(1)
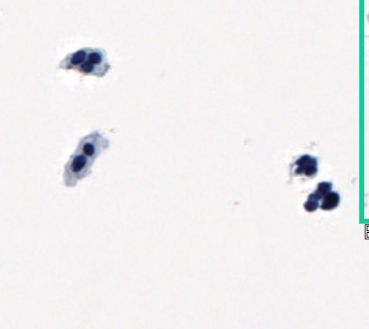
Papanicolaou-stained cervical cytology.
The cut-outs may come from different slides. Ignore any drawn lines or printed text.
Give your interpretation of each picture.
This shows polymorphonuclear neutrophil(s).
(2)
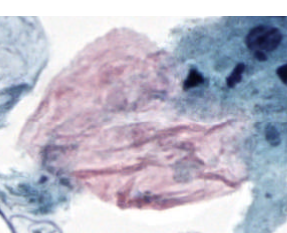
Read as superficial squamous cell(s).
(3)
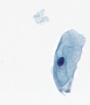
Intermediate squamous cell(s).
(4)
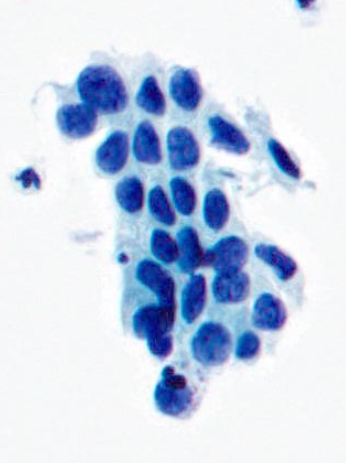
Interpretation: adenocarcinoma in situ (AIS).
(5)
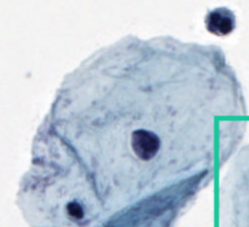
This shows intermediate squamous cell(s).